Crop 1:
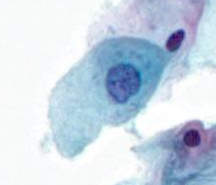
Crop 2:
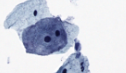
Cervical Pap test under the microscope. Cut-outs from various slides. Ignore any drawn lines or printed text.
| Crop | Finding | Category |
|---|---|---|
| 1 | squamous metaplasia | non-neoplastic finding |
| 2 | Gardnerella vaginalis (shift in flora suggestive of bacterial vaginosis) | organism |